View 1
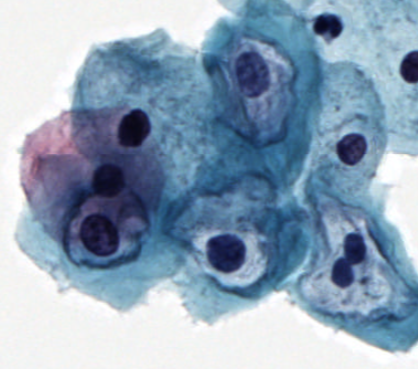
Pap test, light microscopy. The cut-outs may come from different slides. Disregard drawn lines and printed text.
Finding: low-grade squamous intraepithelial lesion (LSIL)
Category: epithelial cell abnormality, squamous
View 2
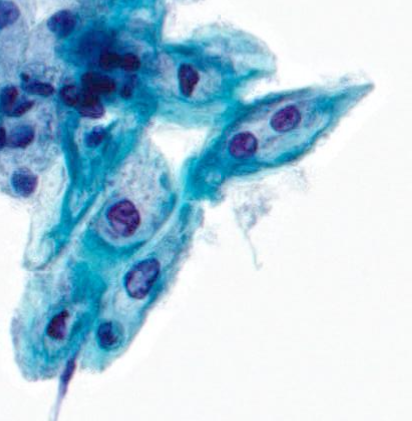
Finding: ASC-US
Category: epithelial cell abnormality, squamous
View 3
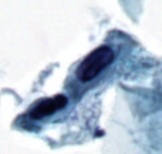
Finding: HSIL
Category: epithelial cell abnormality, squamous
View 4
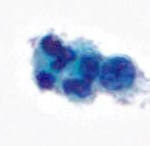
Finding: HSIL
Category: epithelial cell abnormality, squamous
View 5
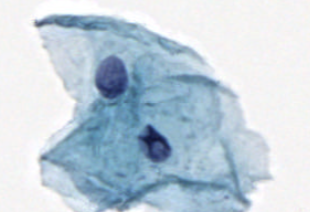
Finding: intermediate squamous cell(s)
Category: normal cellular component